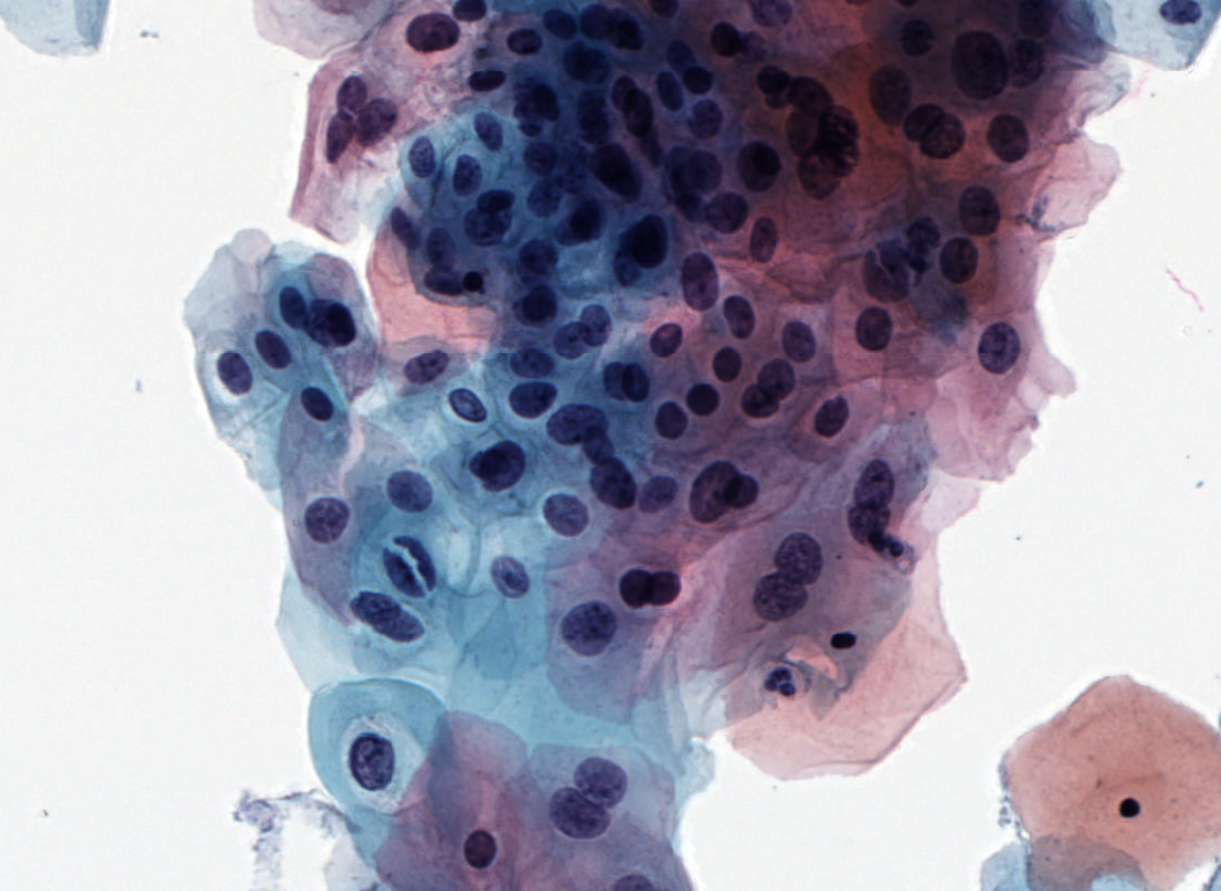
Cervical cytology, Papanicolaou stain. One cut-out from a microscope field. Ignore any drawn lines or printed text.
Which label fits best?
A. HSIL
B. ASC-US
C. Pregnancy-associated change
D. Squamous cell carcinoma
B. ASC-US